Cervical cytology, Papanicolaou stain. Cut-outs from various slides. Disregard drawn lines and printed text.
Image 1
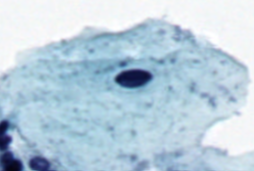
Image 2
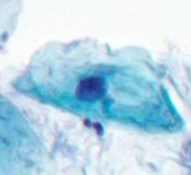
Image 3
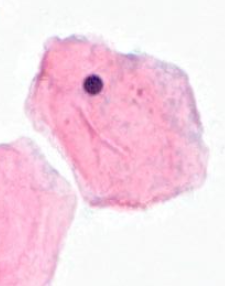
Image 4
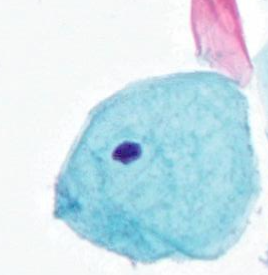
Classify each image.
Image 1: superficial squamous cell(s)
Image 2: intermediate squamous cell(s)
Image 3: superficial squamous cell(s)
Image 4: intermediate squamous cell(s)